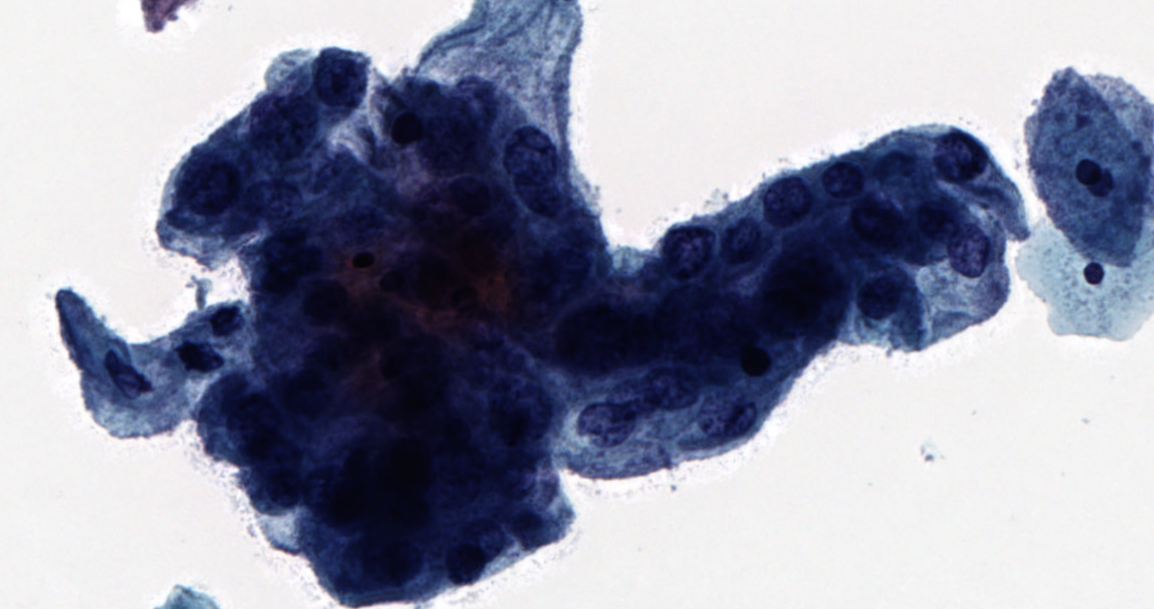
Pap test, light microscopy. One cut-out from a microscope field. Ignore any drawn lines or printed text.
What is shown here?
High-grade squamous intraepithelial lesion (HSIL). Category: epithelial cell abnormality, squamous.